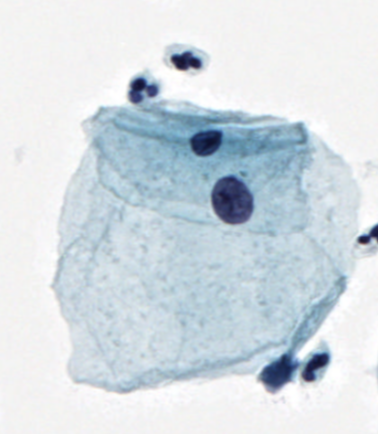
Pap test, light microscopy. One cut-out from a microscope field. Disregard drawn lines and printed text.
Seen here: intermediate squamous cell(s) (category: normal cellular component).